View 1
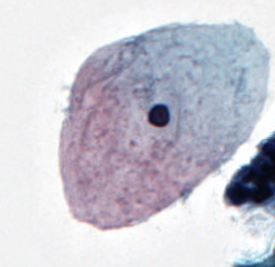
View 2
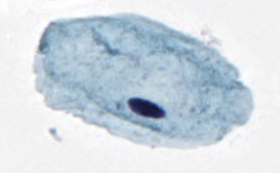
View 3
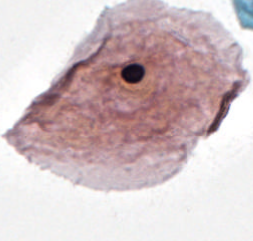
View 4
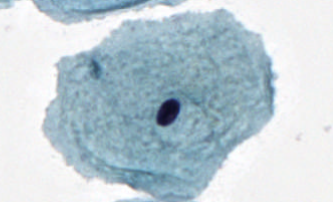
Papanicolaou-stained cervical cytology.
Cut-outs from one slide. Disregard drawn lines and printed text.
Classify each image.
View 1: superficial squamous cell(s)
View 2: superficial squamous cell(s)
View 3: superficial squamous cell(s)
View 4: superficial squamous cell(s)